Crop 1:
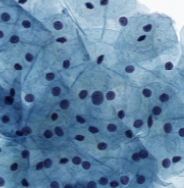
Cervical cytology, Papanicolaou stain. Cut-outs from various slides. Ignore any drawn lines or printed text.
Finding: ASC-US
Category: epithelial cell abnormality, squamous
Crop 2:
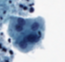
Finding: squamous metaplasia
Category: non-neoplastic finding
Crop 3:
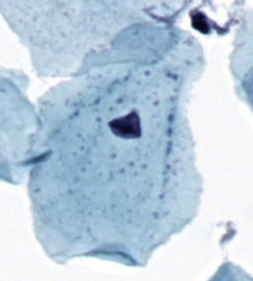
Finding: intermediate squamous cell(s)
Category: normal cellular component
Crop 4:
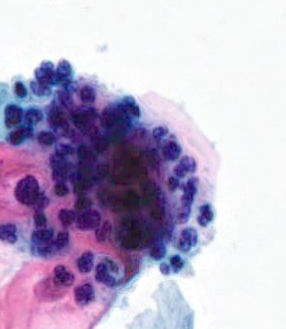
Finding: polymorphonuclear neutrophil(s)